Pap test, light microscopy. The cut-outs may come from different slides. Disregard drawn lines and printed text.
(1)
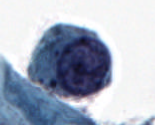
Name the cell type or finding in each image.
ASC-H. Category: epithelial cell abnormality, squamous.
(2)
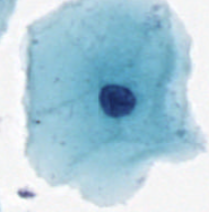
Interpretation: intermediate squamous cell(s).
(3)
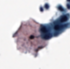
This shows superficial squamous cell(s).
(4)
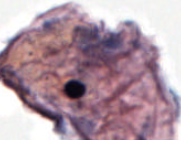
Read as superficial squamous cell(s).
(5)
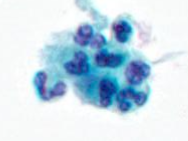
This shows polymorphonuclear neutrophil(s).